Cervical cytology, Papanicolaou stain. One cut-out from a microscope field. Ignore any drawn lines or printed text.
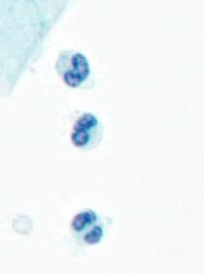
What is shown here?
The finding here is polymorphonuclear neutrophil(s).